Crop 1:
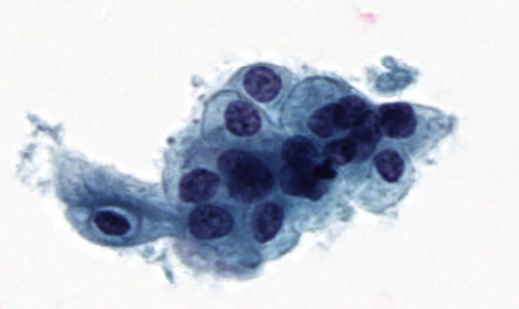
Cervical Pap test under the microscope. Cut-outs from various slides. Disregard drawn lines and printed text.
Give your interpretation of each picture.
This shows low-grade squamous intraepithelial lesion (LSIL).
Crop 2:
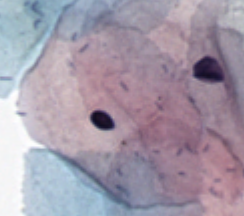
Superficial squamous cell(s). Category: normal cellular component.
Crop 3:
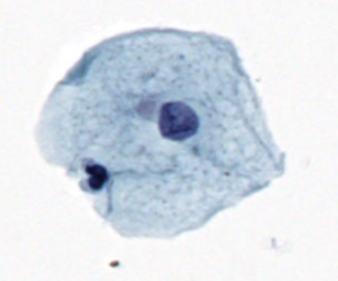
The finding here is intermediate squamous cell(s).
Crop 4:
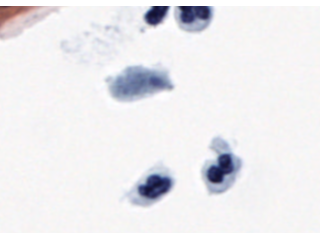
The finding here is Trichomonas vaginalis.
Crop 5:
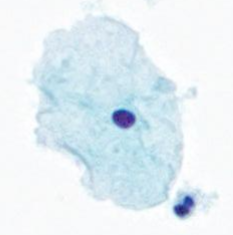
Seen here: superficial squamous cell(s) (category: normal cellular component).